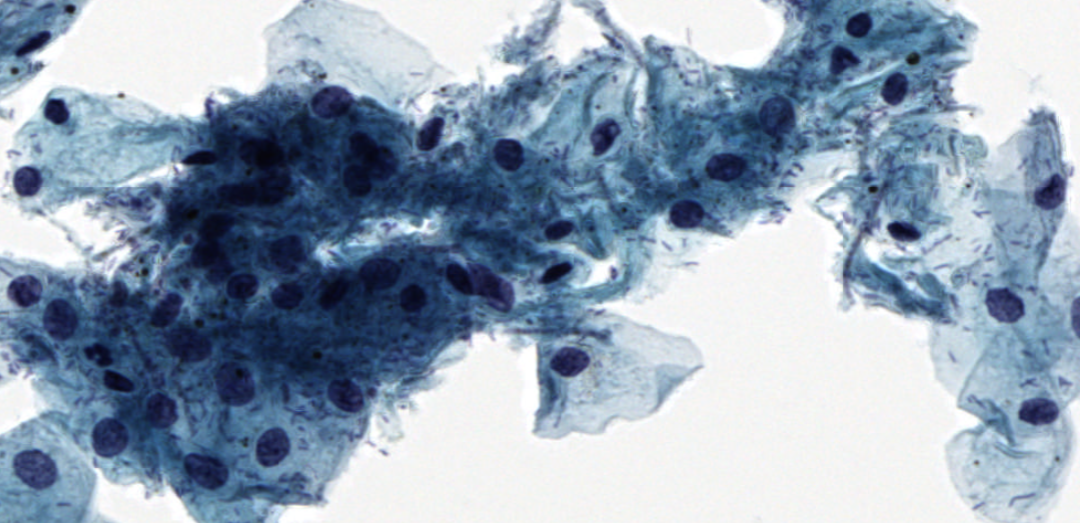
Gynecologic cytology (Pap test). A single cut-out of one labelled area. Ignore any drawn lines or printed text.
Fungal organisms morphologically consistent with Candida spp. Category: organism.